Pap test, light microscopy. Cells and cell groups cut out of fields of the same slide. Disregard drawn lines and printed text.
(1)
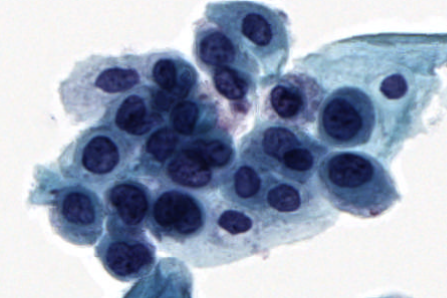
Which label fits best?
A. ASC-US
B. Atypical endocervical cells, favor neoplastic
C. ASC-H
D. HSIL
D. HSIL
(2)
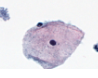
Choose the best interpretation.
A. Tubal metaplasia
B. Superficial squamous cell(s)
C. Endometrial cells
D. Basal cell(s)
B. Superficial squamous cell(s)
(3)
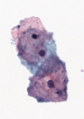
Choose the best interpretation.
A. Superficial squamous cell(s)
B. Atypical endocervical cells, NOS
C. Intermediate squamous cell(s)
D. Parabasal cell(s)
A. Superficial squamous cell(s)